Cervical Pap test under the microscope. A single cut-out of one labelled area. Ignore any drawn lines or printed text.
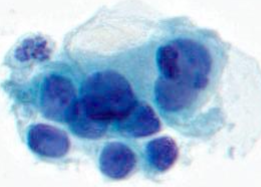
The finding here is atypical glandular cells, favor neoplastic.